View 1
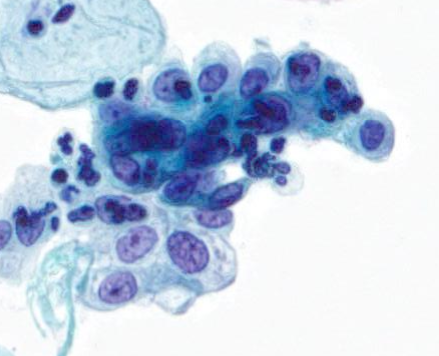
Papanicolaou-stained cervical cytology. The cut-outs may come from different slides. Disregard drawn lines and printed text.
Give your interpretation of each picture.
This shows high-grade squamous intraepithelial lesion (HSIL).
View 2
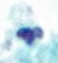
Interpretation: polymorphonuclear neutrophil(s).
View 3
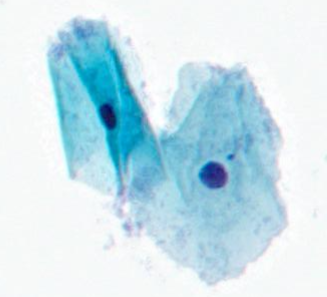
Seen here: intermediate squamous cell(s) (category: normal cellular component).
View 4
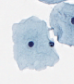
Read as intermediate squamous cell(s).
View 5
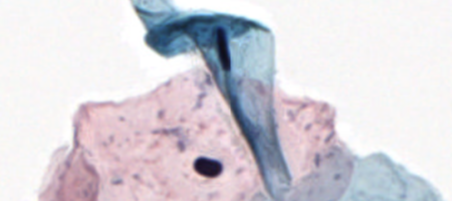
The finding here is superficial squamous cell(s).
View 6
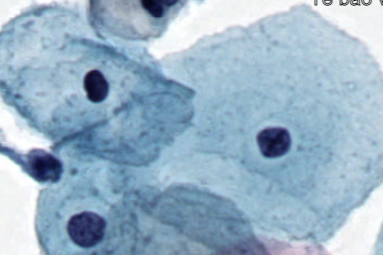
Intermediate squamous cell(s).